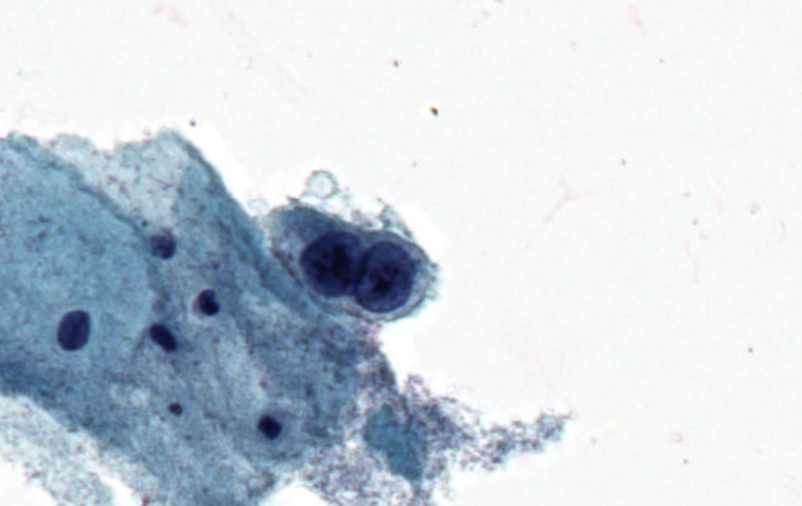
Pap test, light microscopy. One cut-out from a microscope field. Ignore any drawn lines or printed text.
Atypical endocervical cells, not otherwise specified. Category: epithelial cell abnormality, glandular.